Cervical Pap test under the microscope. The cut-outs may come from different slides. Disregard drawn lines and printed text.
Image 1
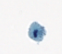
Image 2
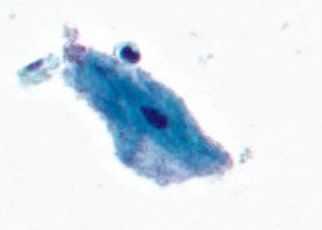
Image 1: parabasal cell(s)
Image 2: shift in flora suggestive of bacterial vaginosis